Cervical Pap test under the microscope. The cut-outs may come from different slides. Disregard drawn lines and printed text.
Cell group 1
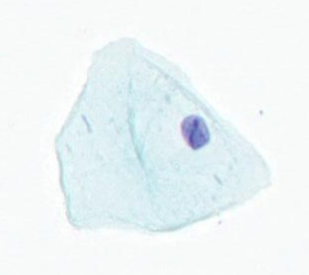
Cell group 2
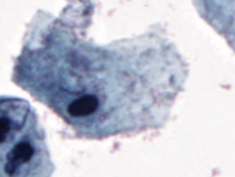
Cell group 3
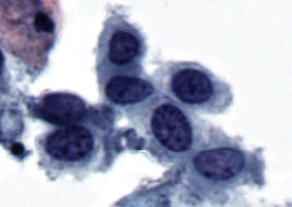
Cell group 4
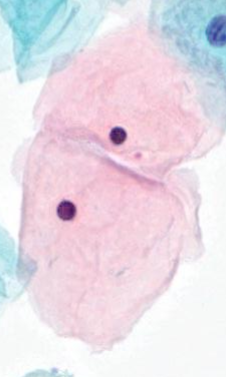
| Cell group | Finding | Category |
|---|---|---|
| 1 | intermediate squamous cell(s) | normal cellular component |
| 2 | superficial squamous cell(s) | normal cellular component |
| 3 | high-grade squamous intraepithelial lesion (HSIL) | epithelial cell abnormality, squamous |
| 4 | superficial squamous cell(s) | normal cellular component |